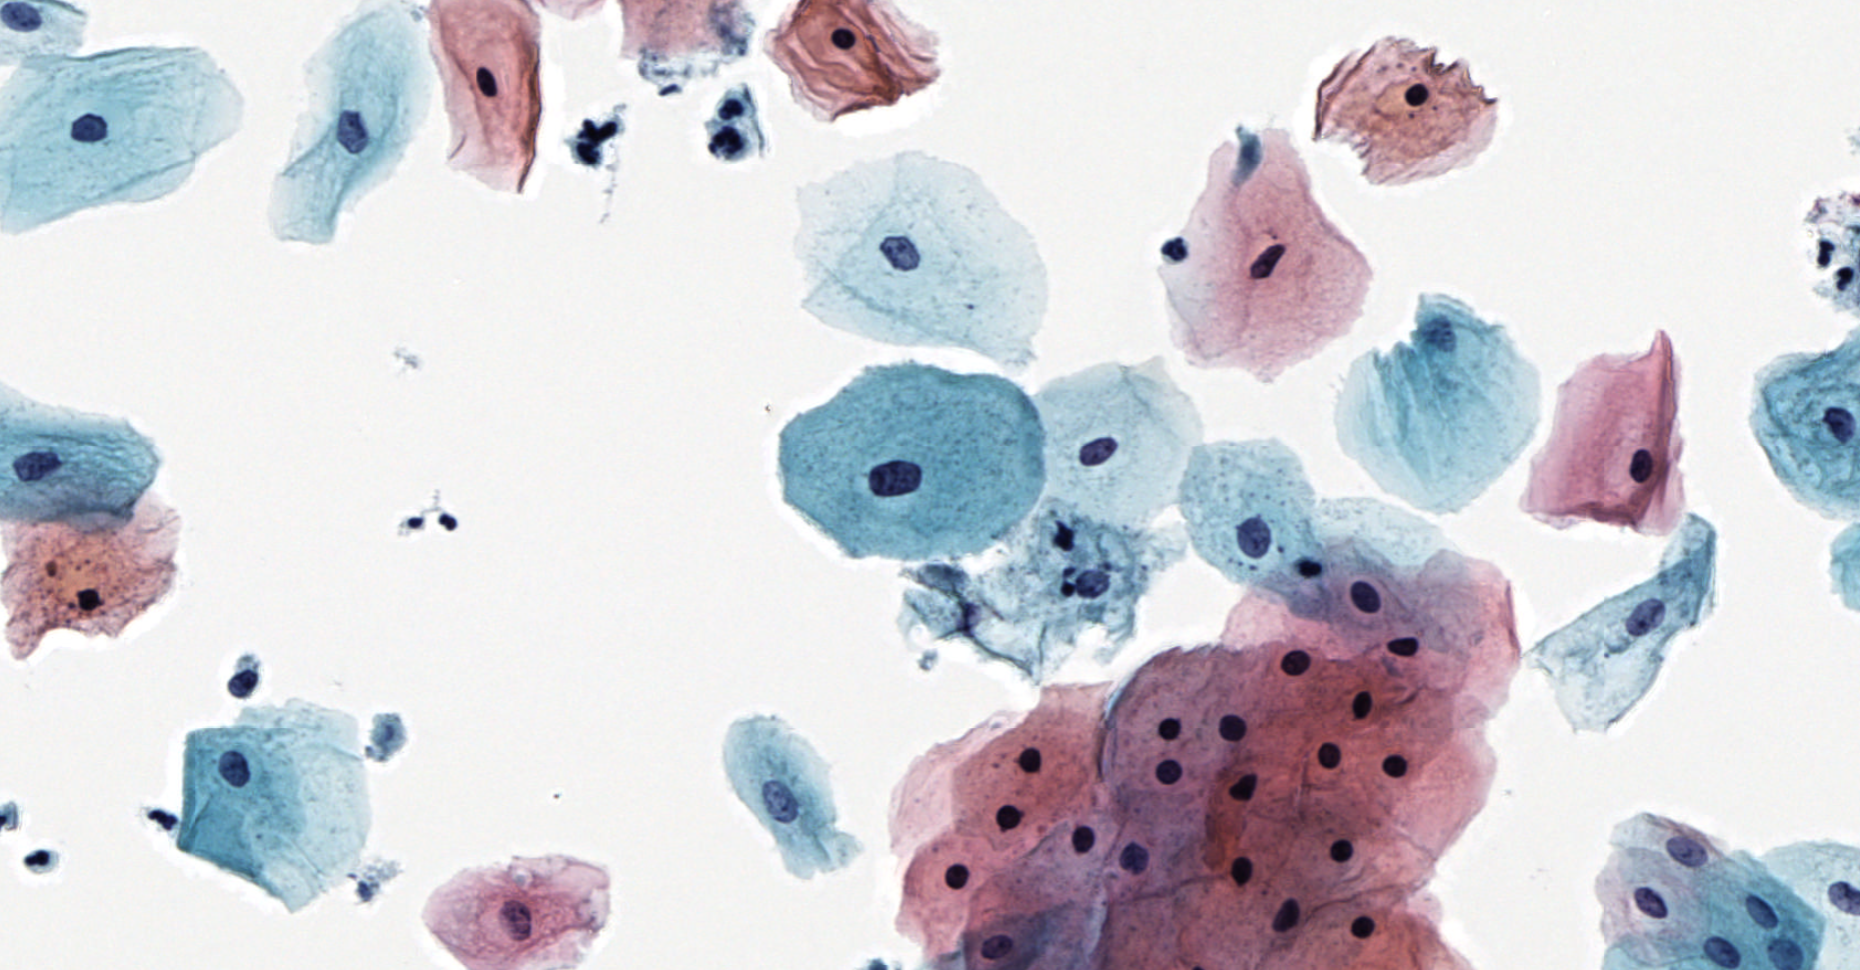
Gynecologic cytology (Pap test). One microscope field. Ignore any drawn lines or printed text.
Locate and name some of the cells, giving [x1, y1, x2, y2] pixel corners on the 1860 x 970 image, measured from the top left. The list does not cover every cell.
1. Intermediate squamous cell(s): [0, 409, 242, 622]
2. Intermediate squamous cell(s): [16, 15, 242, 255]
3. Intermediate squamous cell(s): [120, 692, 414, 934]
4. Intermediate squamous cell(s): [260, 25, 446, 258]
5. Polymorphonuclear neutrophil(s): [364, 443, 479, 599]
6. Intermediate squamous cell(s): [667, 678, 882, 900]
7. Intermediate squamous cell(s): [733, 344, 1077, 586]
8. Intermediate squamous cell(s): [769, 138, 1054, 337]
9. Superficial squamous cell(s): [957, 717, 1192, 936]
10. Superficial squamous cell(s): [1222, 563, 1450, 823]
11. Superficial squamous cell(s): [1278, 22, 1538, 208]
12. Intermediate squamous cell(s): [1344, 282, 1545, 504]
13. Intermediate squamous cell(s): [1518, 549, 1767, 740]